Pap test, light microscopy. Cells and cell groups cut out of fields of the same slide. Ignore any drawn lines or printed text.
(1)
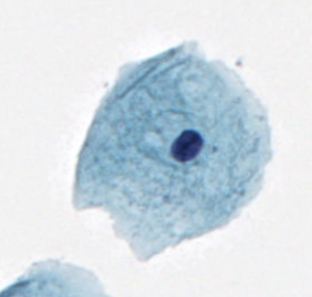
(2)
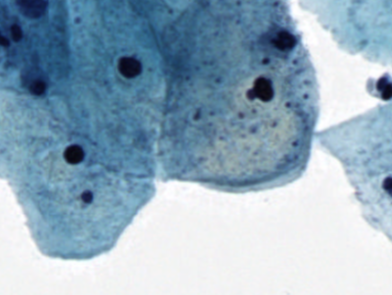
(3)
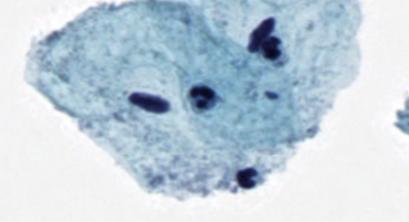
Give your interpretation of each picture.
Image 1: intermediate squamous cell(s)
Image 2: superficial squamous cell(s)
Image 3: superficial squamous cell(s)